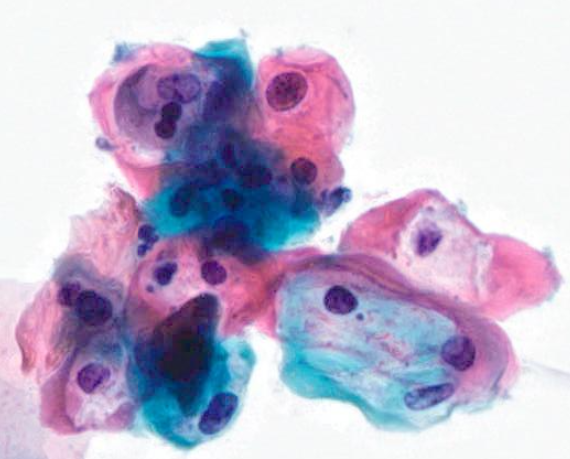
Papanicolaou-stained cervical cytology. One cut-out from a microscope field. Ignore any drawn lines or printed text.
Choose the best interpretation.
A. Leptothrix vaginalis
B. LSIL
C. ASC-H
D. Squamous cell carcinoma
B. LSIL